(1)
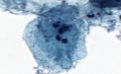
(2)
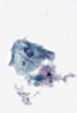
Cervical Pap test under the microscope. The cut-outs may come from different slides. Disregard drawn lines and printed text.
Image 1: shift in flora suggestive of bacterial vaginosis
Image 2: intermediate squamous cell(s)